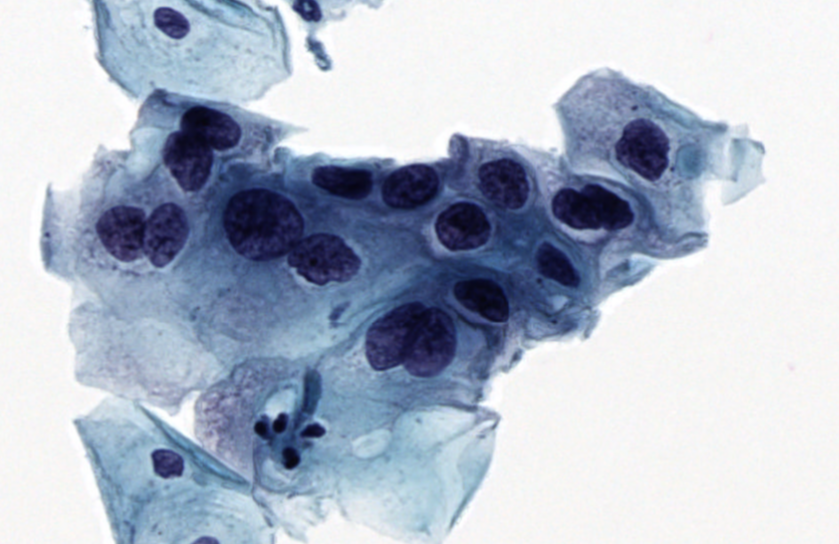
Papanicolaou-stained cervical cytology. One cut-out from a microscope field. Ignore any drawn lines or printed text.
HSIL.